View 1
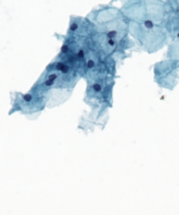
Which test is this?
Cervical cytology, Papanicolaou stain.
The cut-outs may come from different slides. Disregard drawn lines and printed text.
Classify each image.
Shift in flora suggestive of bacterial vaginosis. Category: organism.
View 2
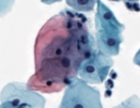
Intermediate squamous cell(s). Category: normal cellular component.
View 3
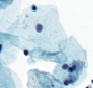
Intermediate squamous cell(s).
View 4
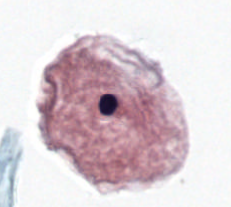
Seen here: superficial squamous cell(s) (category: normal cellular component).
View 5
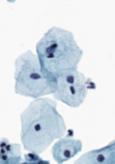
Interpretation: superficial squamous cell(s).